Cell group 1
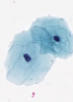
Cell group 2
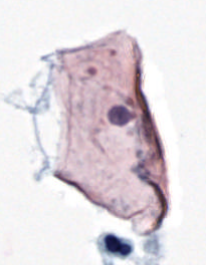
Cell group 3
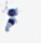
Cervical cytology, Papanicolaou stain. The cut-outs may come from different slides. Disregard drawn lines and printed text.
Cell group 1: intermediate squamous cell(s)
Cell group 2: superficial squamous cell(s)
Cell group 3: neutrophil(s)